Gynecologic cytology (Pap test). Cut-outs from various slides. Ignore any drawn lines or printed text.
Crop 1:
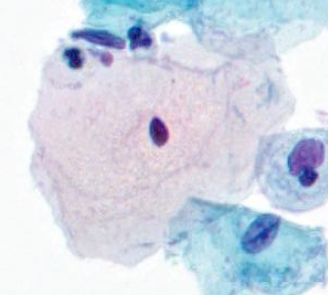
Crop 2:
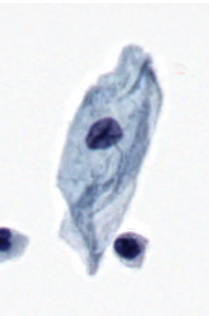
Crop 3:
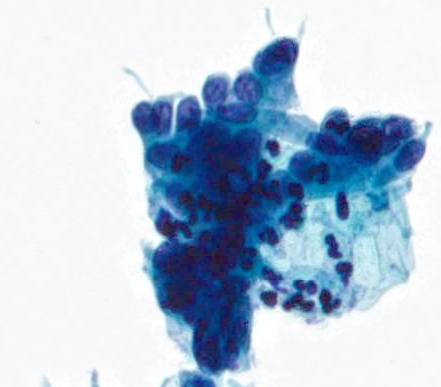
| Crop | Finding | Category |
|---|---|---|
| 1 | superficial squamous cell(s) | normal cellular component |
| 2 | intermediate squamous cell(s) | normal cellular component |
| 3 | endocervical glandular cell(s) | normal cellular component |